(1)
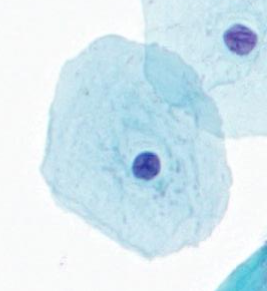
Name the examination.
Gynecologic cytology (Pap test).
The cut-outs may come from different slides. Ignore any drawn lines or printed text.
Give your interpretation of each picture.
Interpretation: intermediate squamous cell(s).
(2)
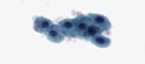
Seen here: parabasal cell(s) (category: normal cellular component).
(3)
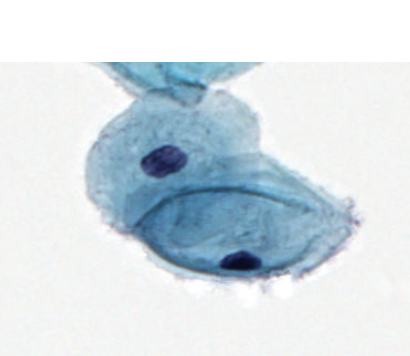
Read as intermediate squamous cell(s).
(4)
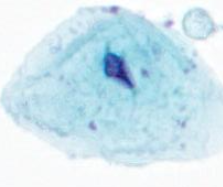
Superficial squamous cell(s). Category: normal cellular component.